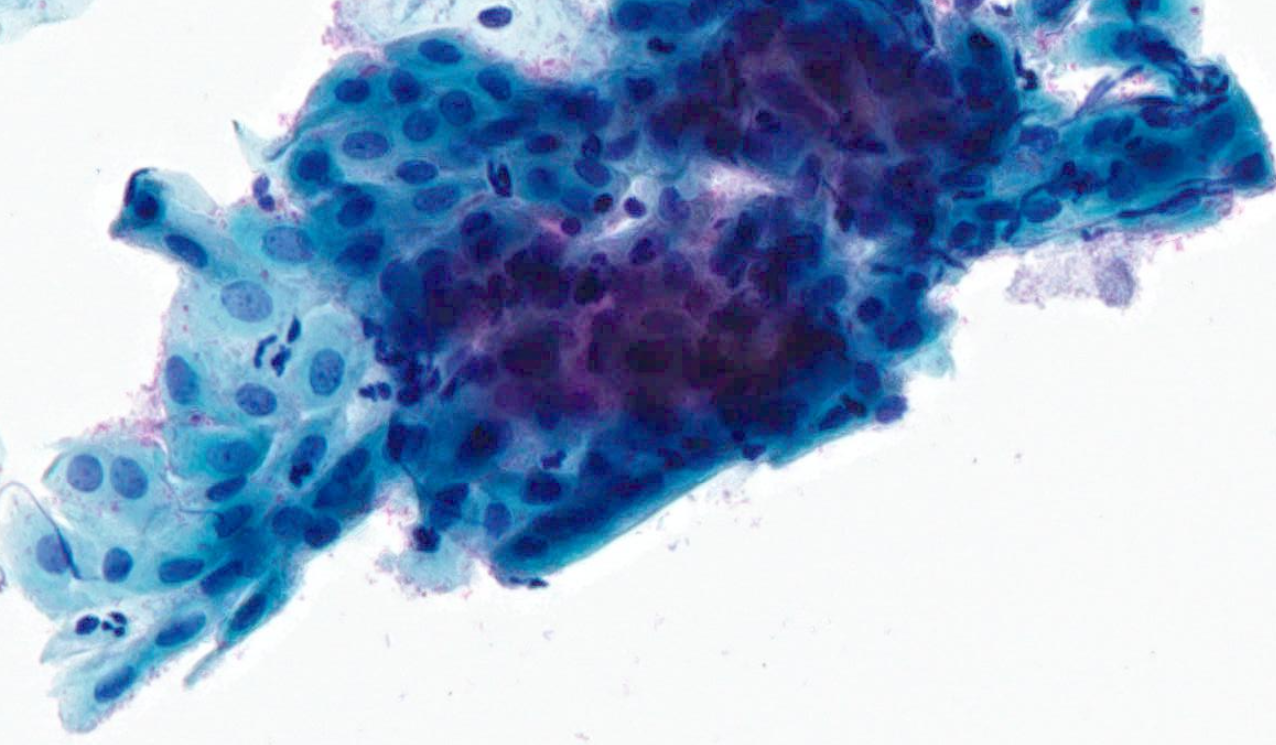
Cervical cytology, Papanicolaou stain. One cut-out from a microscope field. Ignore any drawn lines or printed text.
Finding: squamous metaplasia
Category: non-neoplastic finding